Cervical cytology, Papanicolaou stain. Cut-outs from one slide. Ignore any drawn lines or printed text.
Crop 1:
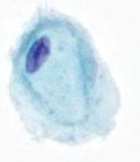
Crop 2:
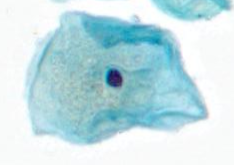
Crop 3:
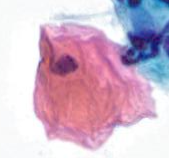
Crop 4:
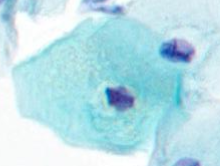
Crop 1: intermediate squamous cell(s)
Crop 2: superficial squamous cell(s)
Crop 3: superficial squamous cell(s)
Crop 4: intermediate squamous cell(s)